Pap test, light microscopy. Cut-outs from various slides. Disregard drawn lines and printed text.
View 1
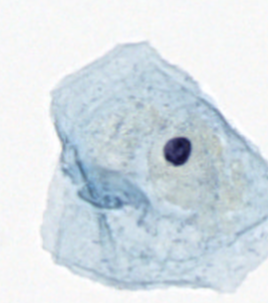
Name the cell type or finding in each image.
Interpretation: intermediate squamous cell(s).
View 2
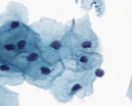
Intermediate squamous cell(s).
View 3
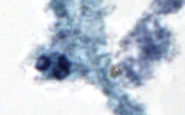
This shows polymorphonuclear neutrophil(s).
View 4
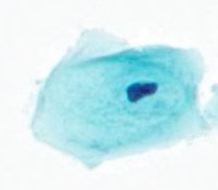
The finding here is superficial squamous cell(s).
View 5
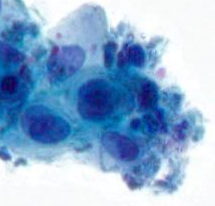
The finding here is ASC-H.
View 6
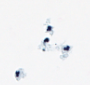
Read as polymorphonuclear neutrophil(s).